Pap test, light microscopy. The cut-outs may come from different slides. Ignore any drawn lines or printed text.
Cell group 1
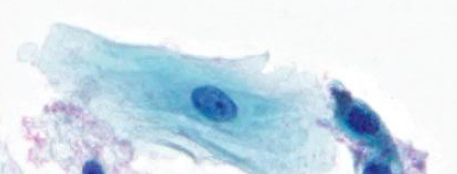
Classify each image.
This shows intermediate squamous cell(s).
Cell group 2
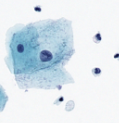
Intermediate squamous cell(s). Category: normal cellular component.
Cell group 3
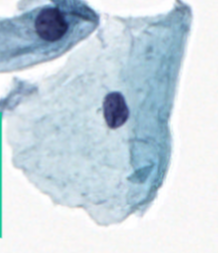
Seen here: intermediate squamous cell(s) (category: normal cellular component).
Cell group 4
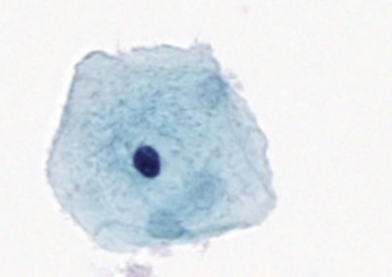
The finding here is intermediate squamous cell(s).